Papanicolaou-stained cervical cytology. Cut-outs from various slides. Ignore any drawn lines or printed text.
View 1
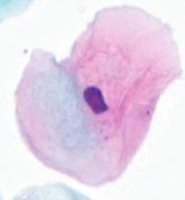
Finding: superficial squamous cell(s)
Category: normal cellular component
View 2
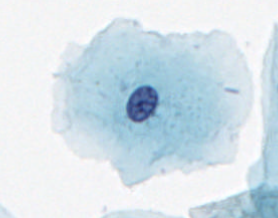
Finding: intermediate squamous cell(s)
Category: normal cellular component
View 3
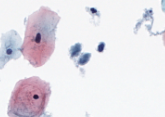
Finding: Trichomonas vaginalis
Category: organism
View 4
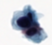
Finding: ASC-H
Category: epithelial cell abnormality, squamous